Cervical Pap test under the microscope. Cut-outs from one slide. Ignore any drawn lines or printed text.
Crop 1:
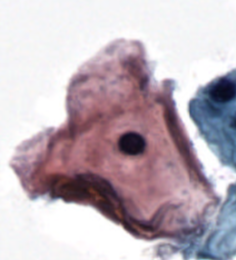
Interpretation: superficial squamous cell(s).
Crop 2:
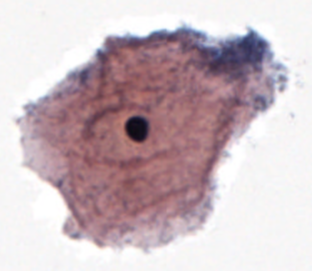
The finding here is superficial squamous cell(s).